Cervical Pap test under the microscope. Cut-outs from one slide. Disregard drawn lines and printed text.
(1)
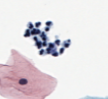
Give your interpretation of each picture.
Read as neutrophil(s).
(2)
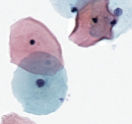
Read as superficial squamous cell(s).
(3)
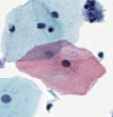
Read as superficial squamous cell(s).
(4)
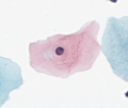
Read as superficial squamous cell(s).
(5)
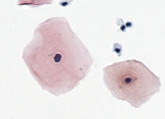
Superficial squamous cell(s).
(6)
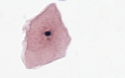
Read as superficial squamous cell(s).